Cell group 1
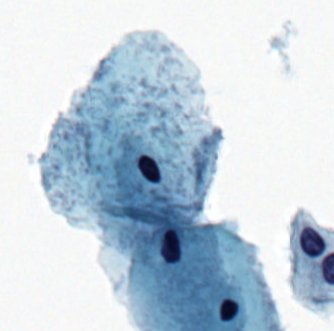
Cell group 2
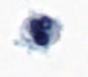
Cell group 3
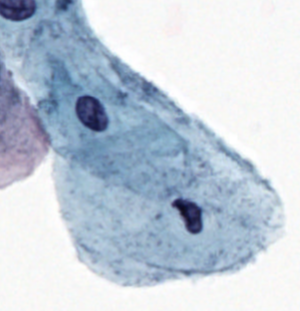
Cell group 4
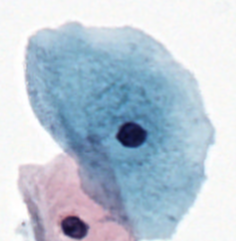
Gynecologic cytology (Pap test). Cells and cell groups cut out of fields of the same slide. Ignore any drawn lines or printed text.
Cell group 1: superficial squamous cell(s)
Cell group 2: polymorphonuclear neutrophil(s)
Cell group 3: intermediate squamous cell(s)
Cell group 4: intermediate squamous cell(s)